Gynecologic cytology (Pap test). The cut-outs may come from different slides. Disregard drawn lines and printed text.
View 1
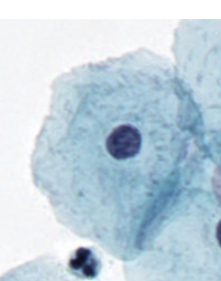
The finding here is intermediate squamous cell(s).
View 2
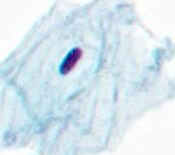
Seen here: superficial squamous cell(s) (category: normal cellular component).
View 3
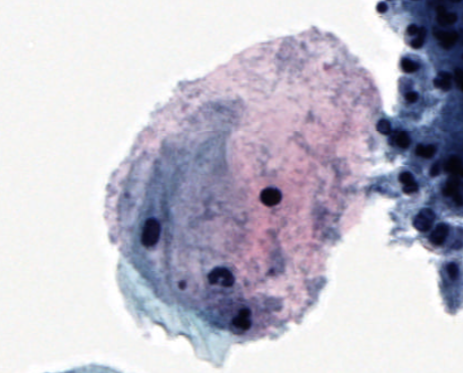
Shift in flora suggestive of bacterial vaginosis.
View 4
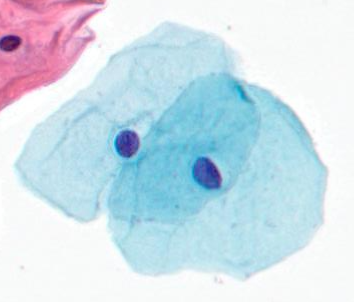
This shows intermediate squamous cell(s).
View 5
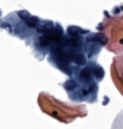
This shows endocervical cell(s).
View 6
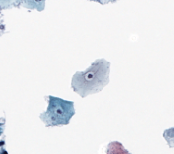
Squamous cell(s) with a perinuclear halo.
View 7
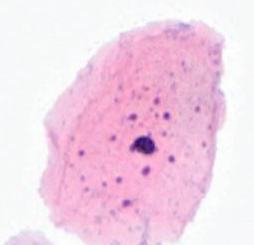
Seen here: superficial squamous cell(s) (category: normal cellular component).
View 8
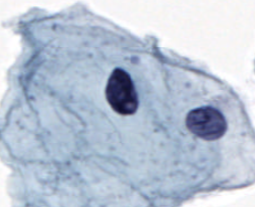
The finding here is intermediate squamous cell(s).